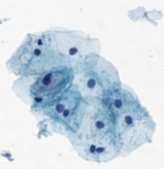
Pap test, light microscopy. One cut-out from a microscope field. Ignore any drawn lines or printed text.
The finding here is intermediate squamous cell(s).